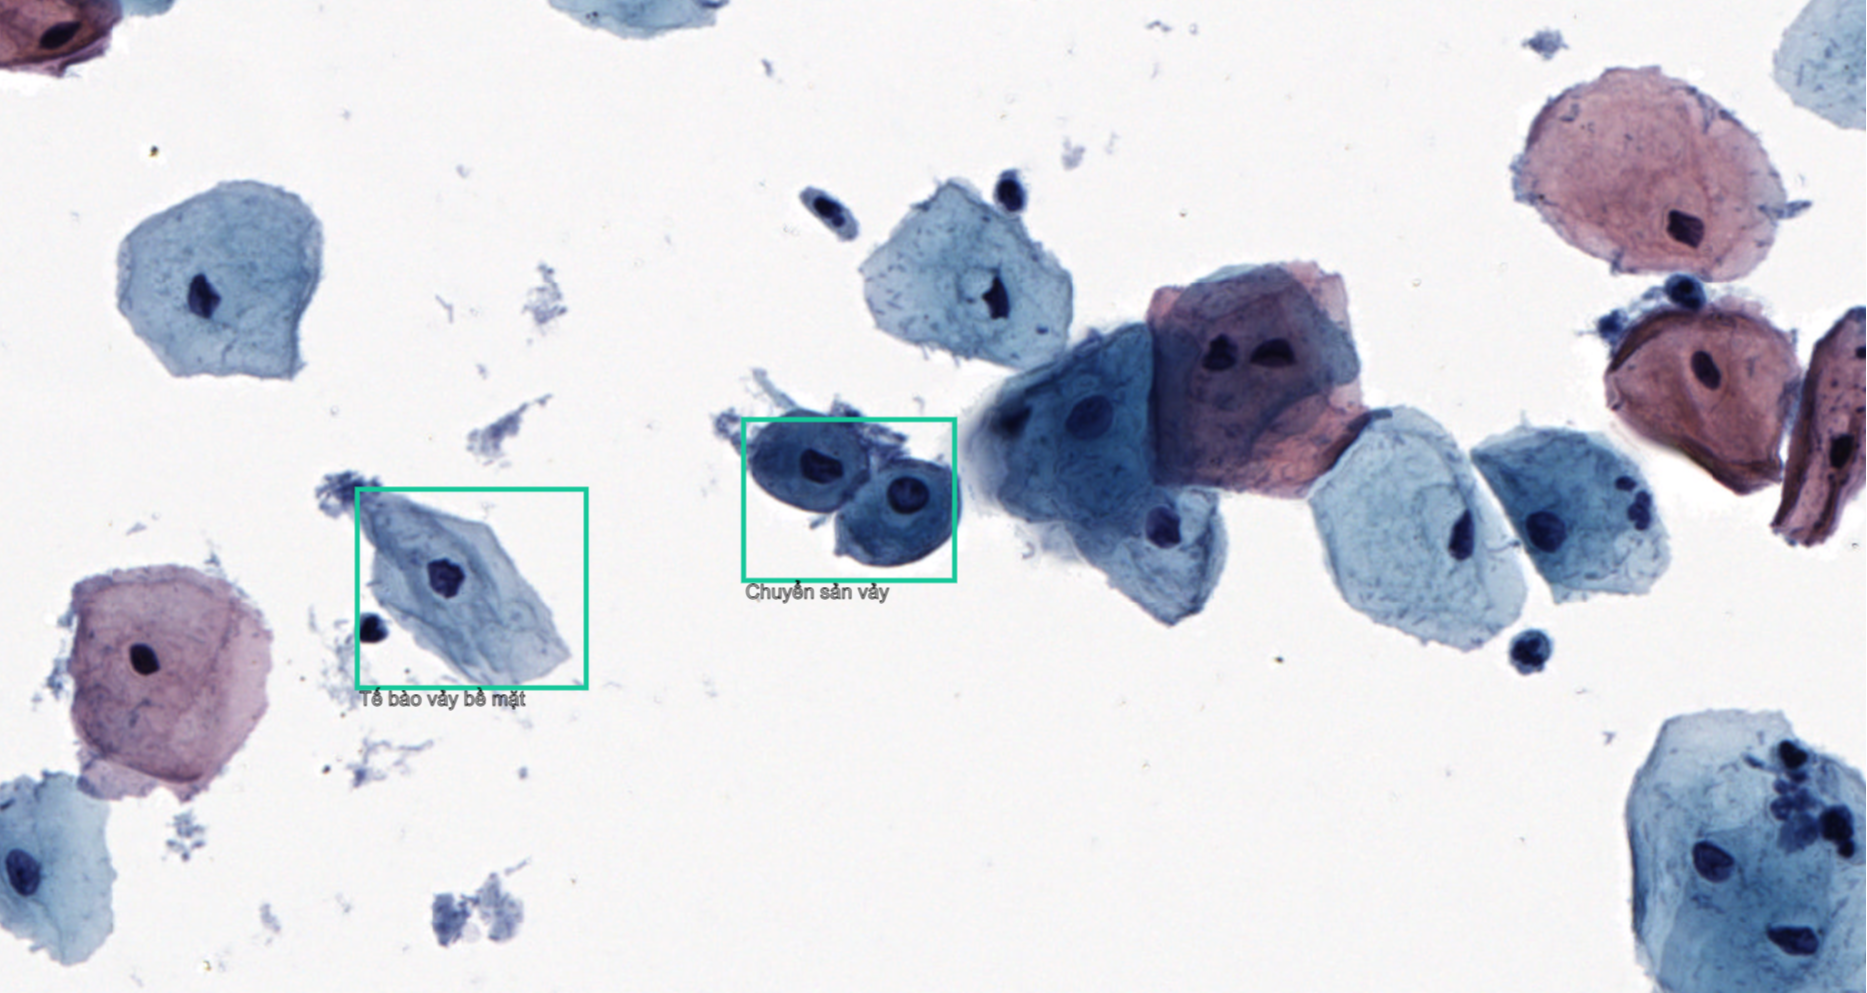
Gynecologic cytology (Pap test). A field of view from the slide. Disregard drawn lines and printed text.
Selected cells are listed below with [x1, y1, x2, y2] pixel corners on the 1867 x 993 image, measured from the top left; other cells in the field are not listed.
- [61, 551, 268, 805]: superficial squamous cell(s)
- [106, 175, 344, 397]: superficial squamous cell(s)
- [358, 490, 587, 688]: superficial squamous cell(s)
- [744, 420, 955, 581]: squamous metaplasia
- [857, 186, 1086, 361]: superficial squamous cell(s)
- [1146, 252, 1311, 474]: superficial squamous cell(s)
- [1311, 425, 1533, 644]: superficial squamous cell(s)
- [1517, 80, 1799, 288]: superficial squamous cell(s)